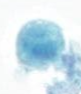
Cervical cytology, Papanicolaou stain.
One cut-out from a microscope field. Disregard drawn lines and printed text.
Trichomonas vaginalis.